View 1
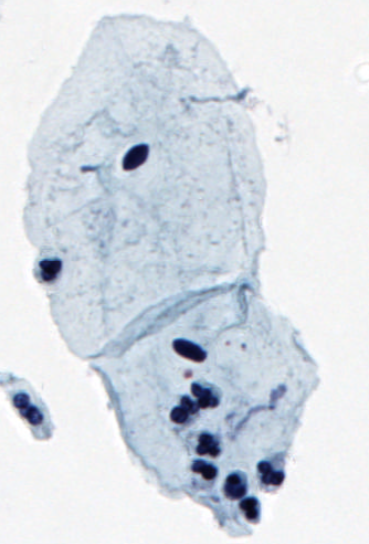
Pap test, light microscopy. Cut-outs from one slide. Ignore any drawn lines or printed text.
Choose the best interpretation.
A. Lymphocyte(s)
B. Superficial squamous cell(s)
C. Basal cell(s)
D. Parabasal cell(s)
B. Superficial squamous cell(s)
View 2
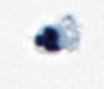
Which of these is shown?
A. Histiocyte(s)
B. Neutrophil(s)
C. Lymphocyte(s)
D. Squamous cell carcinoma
B. Neutrophil(s)
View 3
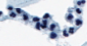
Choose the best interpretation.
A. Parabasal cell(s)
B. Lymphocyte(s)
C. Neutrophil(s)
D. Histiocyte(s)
C. Neutrophil(s)